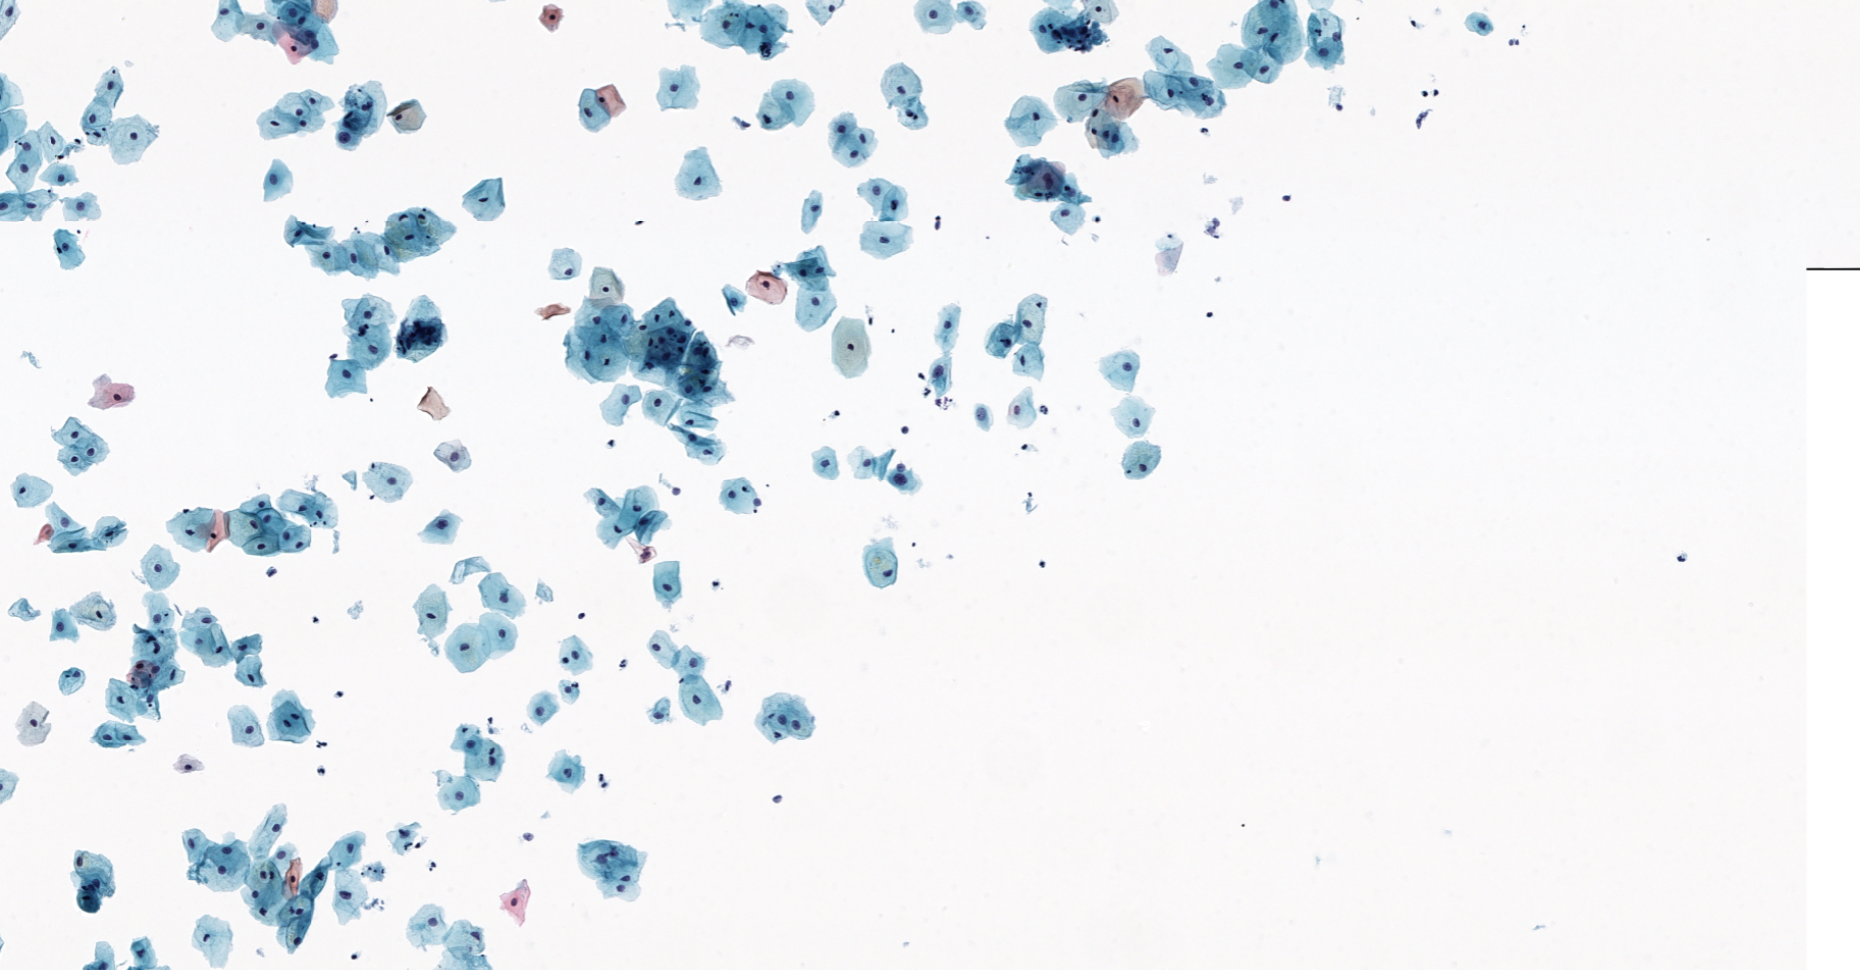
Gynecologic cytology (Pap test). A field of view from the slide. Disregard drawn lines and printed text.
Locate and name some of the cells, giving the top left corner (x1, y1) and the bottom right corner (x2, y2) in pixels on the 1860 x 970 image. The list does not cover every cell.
1. Atypical squamous cells of undetermined significance (ASC-US): x1=872, y1=442, x2=942, y2=501
2. Squamous cell(s) with repair: x1=912, y1=342, x2=979, y2=401